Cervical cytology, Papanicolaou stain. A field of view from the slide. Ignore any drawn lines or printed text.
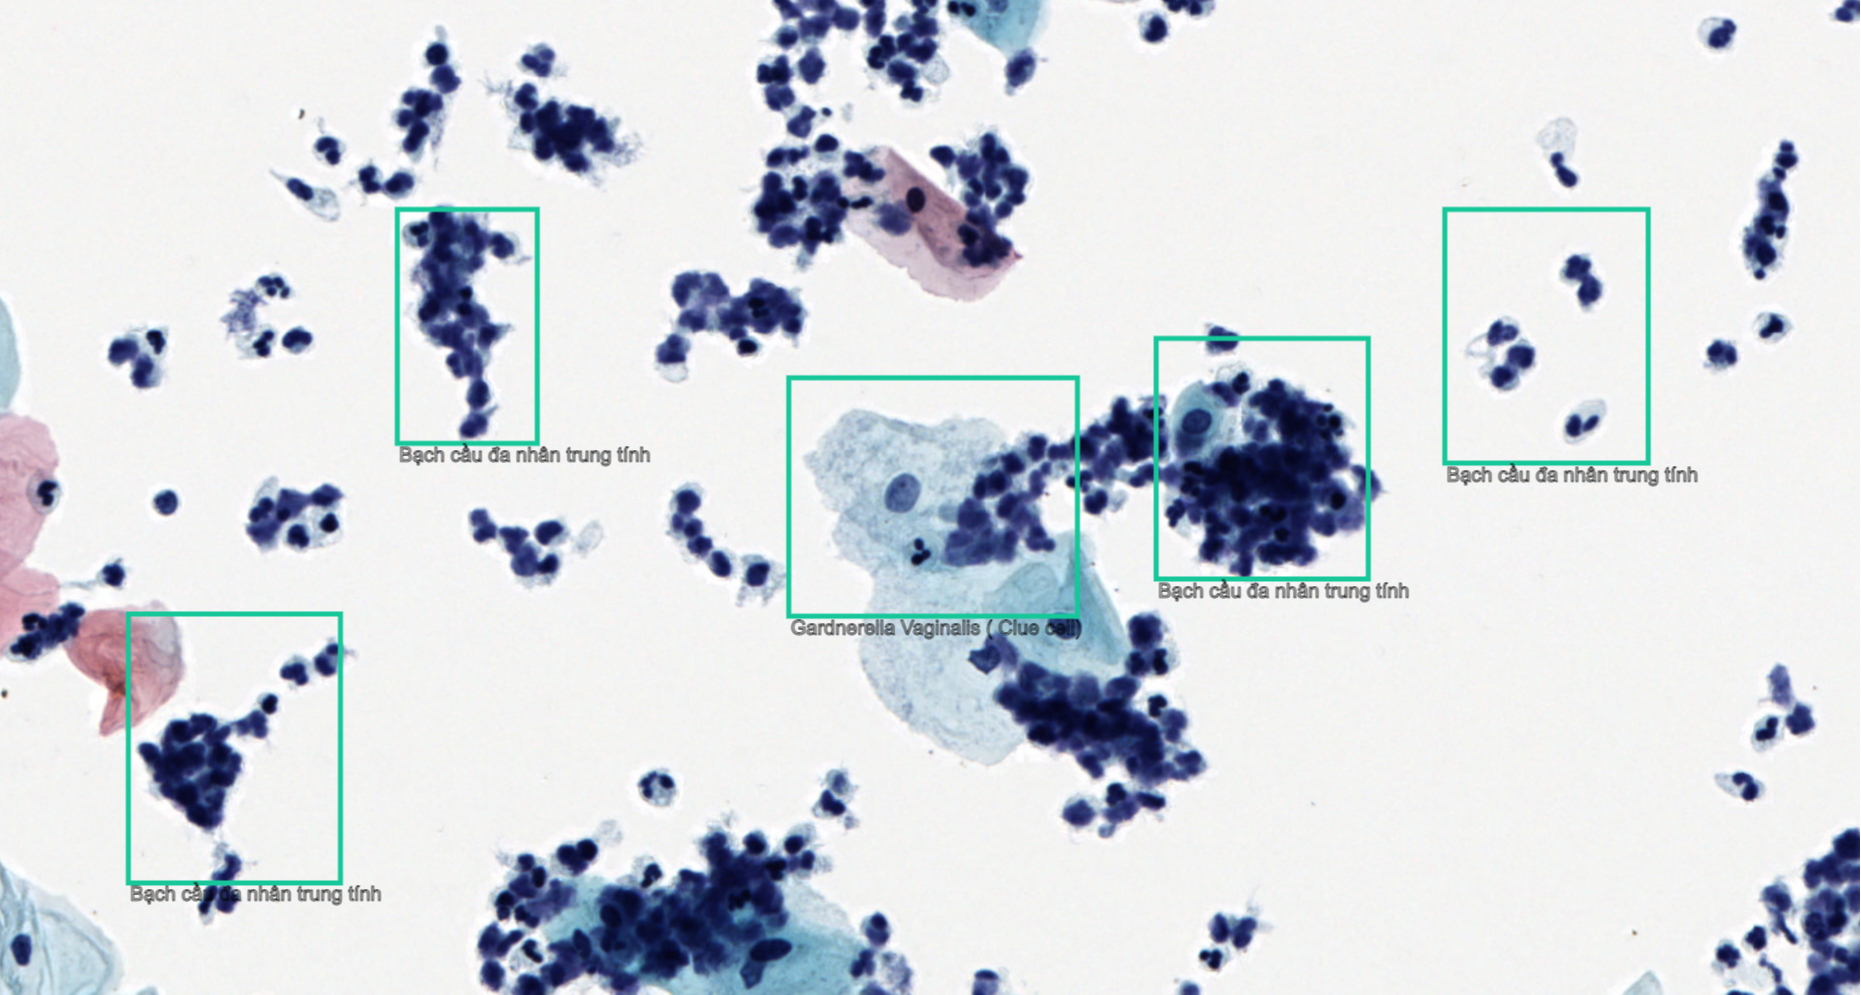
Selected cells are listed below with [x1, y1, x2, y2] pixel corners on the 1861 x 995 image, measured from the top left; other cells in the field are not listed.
- [129, 614, 341, 883]: neutrophil(s)
- [398, 210, 538, 444]: neutrophil(s)
- [606, 206, 798, 381]: neutrophil(s)
- [789, 378, 1078, 617]: intermediate squamous cell(s)
- [1157, 339, 1369, 580]: neutrophil(s)
- [1445, 210, 1649, 464]: neutrophil(s)